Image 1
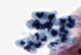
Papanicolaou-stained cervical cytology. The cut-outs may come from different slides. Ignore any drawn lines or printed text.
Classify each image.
Neutrophil(s).
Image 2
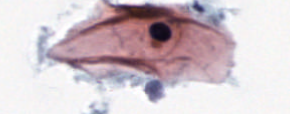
The finding here is superficial squamous cell(s).
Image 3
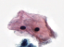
Interpretation: superficial squamous cell(s).
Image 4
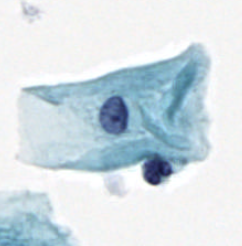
Read as intermediate squamous cell(s).
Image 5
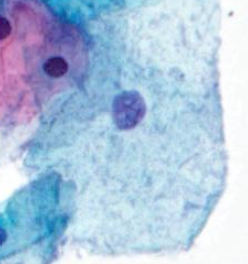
Gardnerella vaginalis (shift in flora suggestive of bacterial vaginosis).